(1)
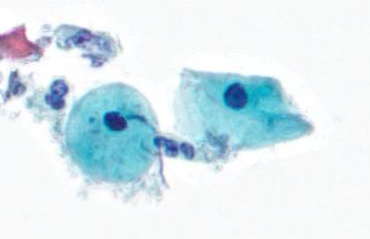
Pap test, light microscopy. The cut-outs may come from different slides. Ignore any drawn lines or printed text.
Finding: intermediate squamous cell(s)
Category: normal cellular component
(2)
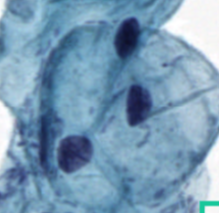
Finding: intermediate squamous cell(s)
Category: normal cellular component
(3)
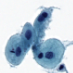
Finding: squamous metaplasia
Category: non-neoplastic finding
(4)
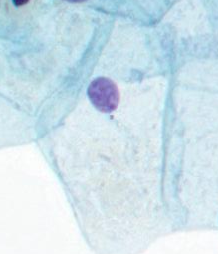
Finding: intermediate squamous cell(s)
Category: normal cellular component
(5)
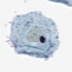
Finding: intermediate squamous cell(s)
Category: normal cellular component
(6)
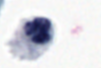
Finding: neutrophil(s)
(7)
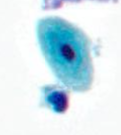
Finding: squamous metaplasia
Category: non-neoplastic finding
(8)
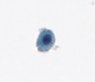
Finding: parabasal cell(s)
Category: normal cellular component